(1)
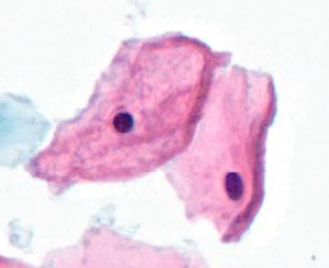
Cervical cytology, Papanicolaou stain.
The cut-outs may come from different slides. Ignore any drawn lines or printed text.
Finding: superficial squamous cell(s)
Category: normal cellular component
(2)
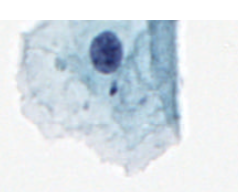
Finding: intermediate squamous cell(s)
Category: normal cellular component